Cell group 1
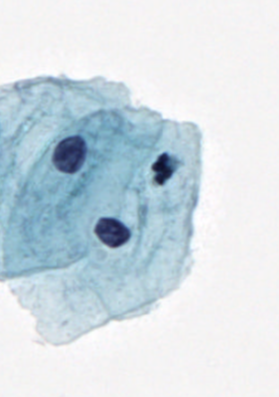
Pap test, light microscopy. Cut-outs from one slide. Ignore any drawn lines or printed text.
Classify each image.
Interpretation: intermediate squamous cell(s).
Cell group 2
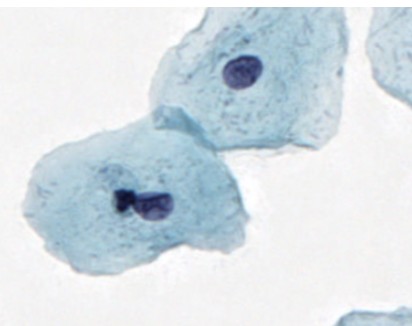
This shows intermediate squamous cell(s).
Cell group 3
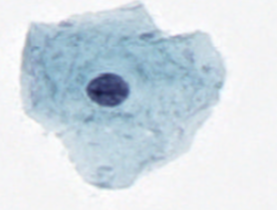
Interpretation: intermediate squamous cell(s).
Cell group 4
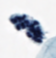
Interpretation: endocervical cell(s).
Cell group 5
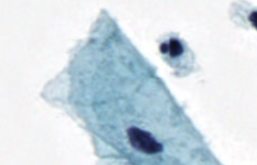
Seen here: intermediate squamous cell(s) (category: normal cellular component).